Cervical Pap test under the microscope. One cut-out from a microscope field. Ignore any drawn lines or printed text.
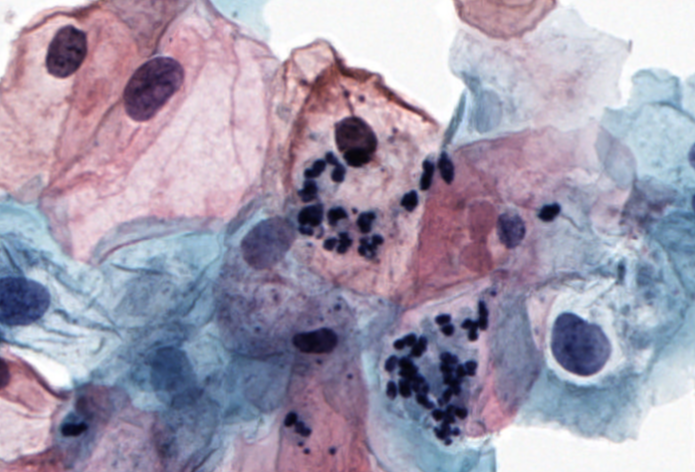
This shows LSIL.